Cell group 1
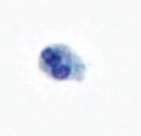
Gynecologic cytology (Pap test).
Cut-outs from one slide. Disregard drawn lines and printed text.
Read as neutrophil(s).
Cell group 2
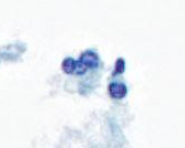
Neutrophil(s).
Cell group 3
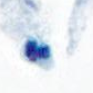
The finding here is neutrophil(s).
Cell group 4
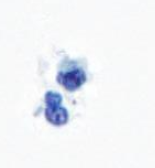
This shows neutrophil(s).
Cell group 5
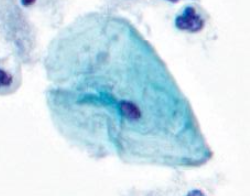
The finding here is superficial squamous cell(s).
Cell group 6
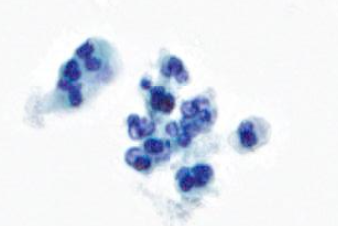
Interpretation: neutrophil(s).